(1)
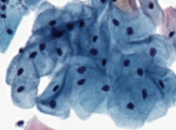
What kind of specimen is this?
Papanicolaou-stained cervical cytology.
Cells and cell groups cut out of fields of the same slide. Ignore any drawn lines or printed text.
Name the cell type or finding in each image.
Interpretation: intermediate squamous cell(s).
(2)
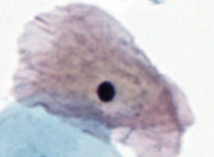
Read as superficial squamous cell(s).
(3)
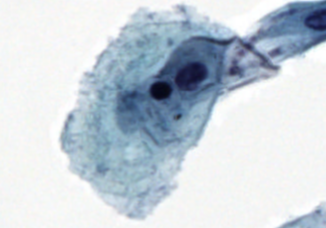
Seen here: intermediate squamous cell(s) (category: normal cellular component).
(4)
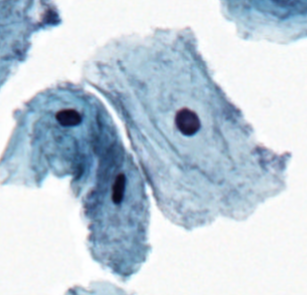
Intermediate squamous cell(s).
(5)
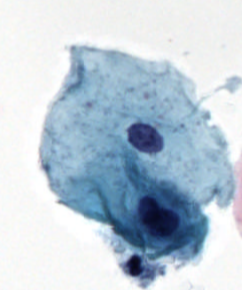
Seen here: intermediate squamous cell(s) (category: normal cellular component).